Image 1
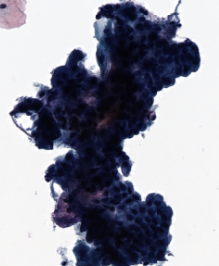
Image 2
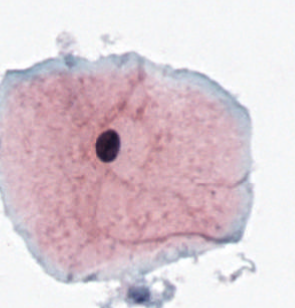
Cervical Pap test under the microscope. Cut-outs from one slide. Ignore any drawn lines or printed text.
Image 1: endocervical cell(s)
Image 2: superficial squamous cell(s)